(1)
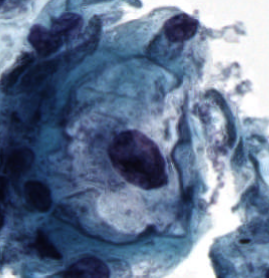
Gynecologic cytology (Pap test).
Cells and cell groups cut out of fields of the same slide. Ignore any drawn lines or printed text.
{"finding": "LSIL", "category": "epithelial cell abnormality, squamous"}
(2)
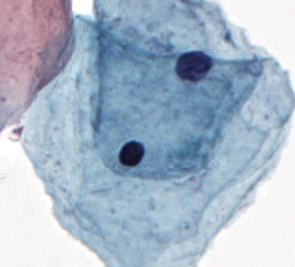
{"finding": "superficial squamous cell(s)", "category": "normal cellular component"}
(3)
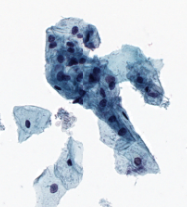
{"finding": "intermediate squamous cell(s)", "category": "normal cellular component"}
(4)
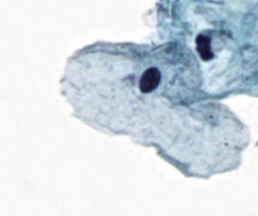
{"finding": "superficial squamous cell(s)", "category": "normal cellular component"}
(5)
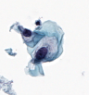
{"finding": "LSIL", "category": "epithelial cell abnormality, squamous"}
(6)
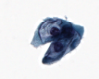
{"finding": "LSIL", "category": "epithelial cell abnormality, squamous"}